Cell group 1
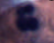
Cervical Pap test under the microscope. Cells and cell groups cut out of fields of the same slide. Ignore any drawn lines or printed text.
This shows polymorphonuclear neutrophil(s).
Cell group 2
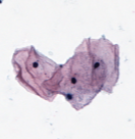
This shows superficial squamous cell(s).
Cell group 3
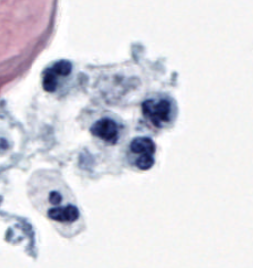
Interpretation: polymorphonuclear neutrophil(s).
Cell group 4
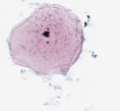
Superficial squamous cell(s).
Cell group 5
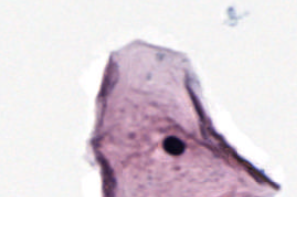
Interpretation: superficial squamous cell(s).